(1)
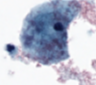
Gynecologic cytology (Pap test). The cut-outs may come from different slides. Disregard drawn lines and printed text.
The finding here is Gardnerella vaginalis.
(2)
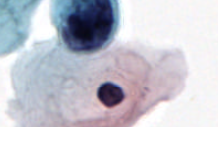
Interpretation: intermediate squamous cell(s).
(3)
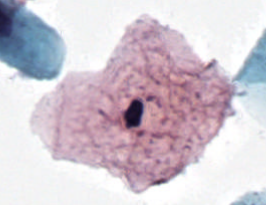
Seen here: superficial squamous cell(s) (category: normal cellular component).
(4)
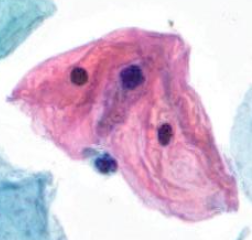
Read as superficial squamous cell(s).